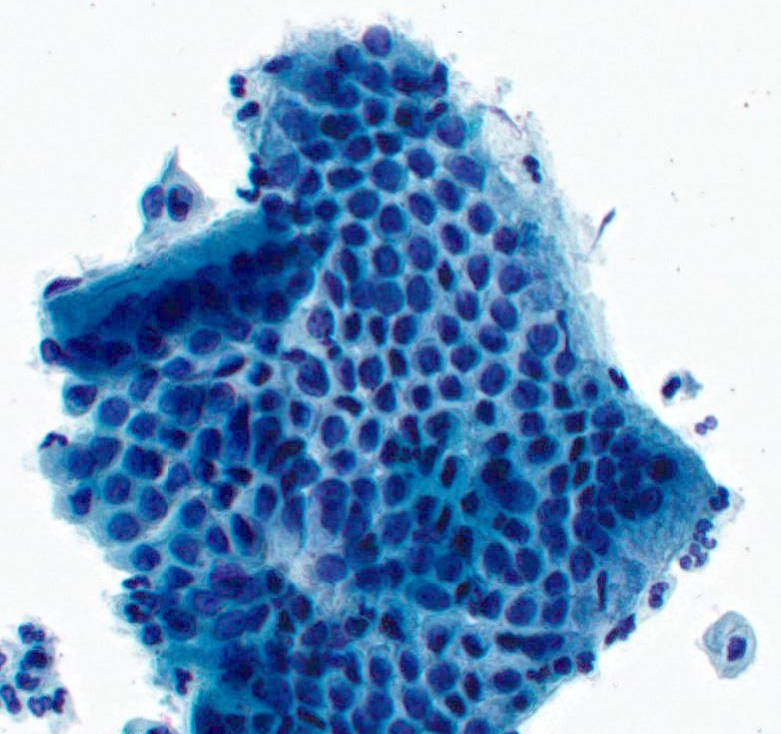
Papanicolaou-stained cervical cytology.
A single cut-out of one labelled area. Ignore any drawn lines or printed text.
Endocervical cell(s). Category: normal cellular component.